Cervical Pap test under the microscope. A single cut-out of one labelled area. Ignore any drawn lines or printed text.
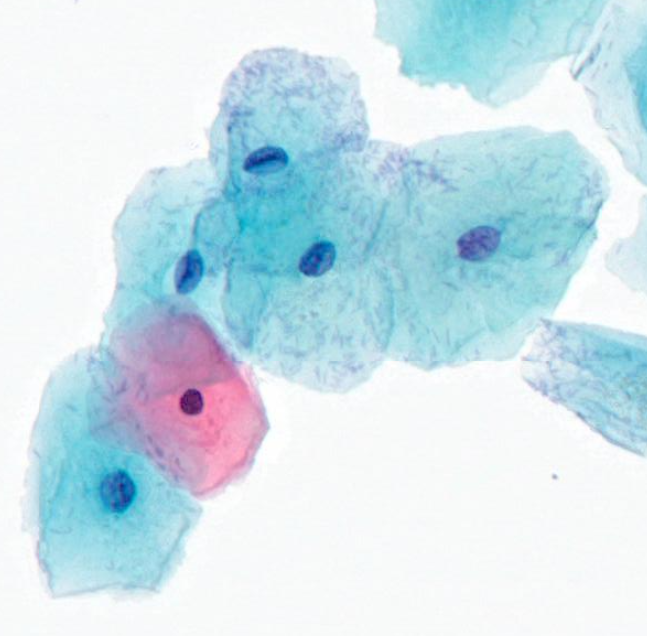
Intermediate squamous cell(s).